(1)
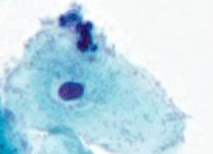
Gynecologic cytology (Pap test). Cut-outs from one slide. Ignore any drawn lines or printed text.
This shows intermediate squamous cell(s).
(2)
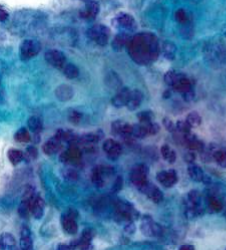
Interpretation: polymorphonuclear neutrophil(s).
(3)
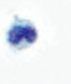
This shows polymorphonuclear neutrophil(s).